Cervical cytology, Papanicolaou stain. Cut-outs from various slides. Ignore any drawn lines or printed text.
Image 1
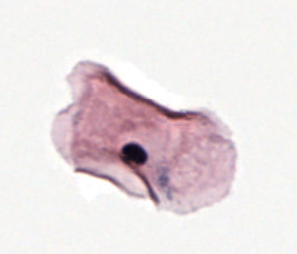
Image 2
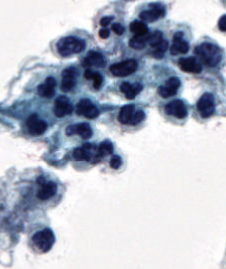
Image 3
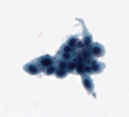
{"image_1": "superficial squamous cell(s)", "image_2": "neutrophil(s)", "image_3": "squamous metaplasia"}